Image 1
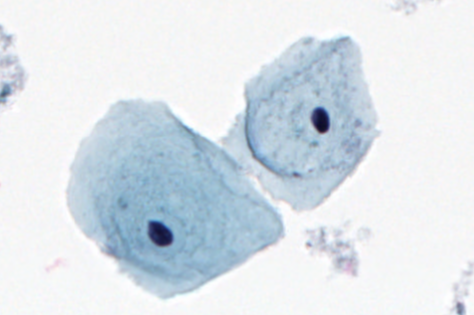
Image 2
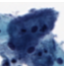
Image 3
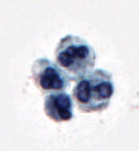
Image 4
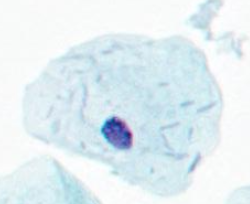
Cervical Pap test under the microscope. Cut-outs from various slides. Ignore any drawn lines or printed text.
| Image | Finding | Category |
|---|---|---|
| 1 | superficial squamous cell(s) | normal cellular component |
| 2 | Gardnerella vaginalis (shift in flora suggestive of bacterial vaginosis) | organism |
| 3 | neutrophil(s) | - |
| 4 | superficial squamous cell(s) | normal cellular component |